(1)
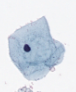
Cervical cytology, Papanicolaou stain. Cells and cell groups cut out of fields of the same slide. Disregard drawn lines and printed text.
Seen here: intermediate squamous cell(s) (category: normal cellular component).
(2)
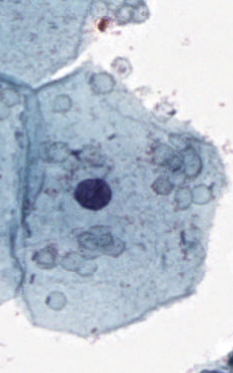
Intermediate squamous cell(s). Category: normal cellular component.
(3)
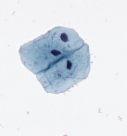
This shows intermediate squamous cell(s).